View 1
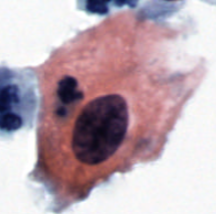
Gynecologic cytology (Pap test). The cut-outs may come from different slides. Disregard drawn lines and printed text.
{"finding": "ASC-US", "category": "epithelial cell abnormality, squamous"}
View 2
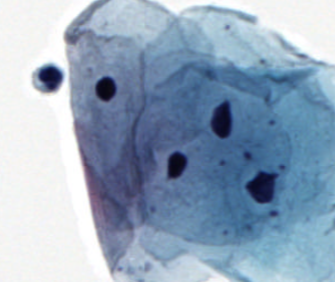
{"finding": "intermediate squamous cell(s)", "category": "normal cellular component"}
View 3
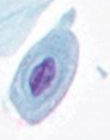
{"finding": "squamous metaplasia", "category": "non-neoplastic finding"}
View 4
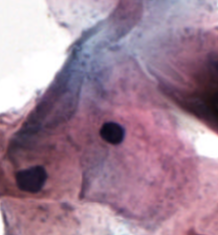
{"finding": "superficial squamous cell(s)", "category": "normal cellular component"}
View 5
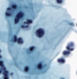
{"finding": "intermediate squamous cell(s)", "category": "normal cellular component"}